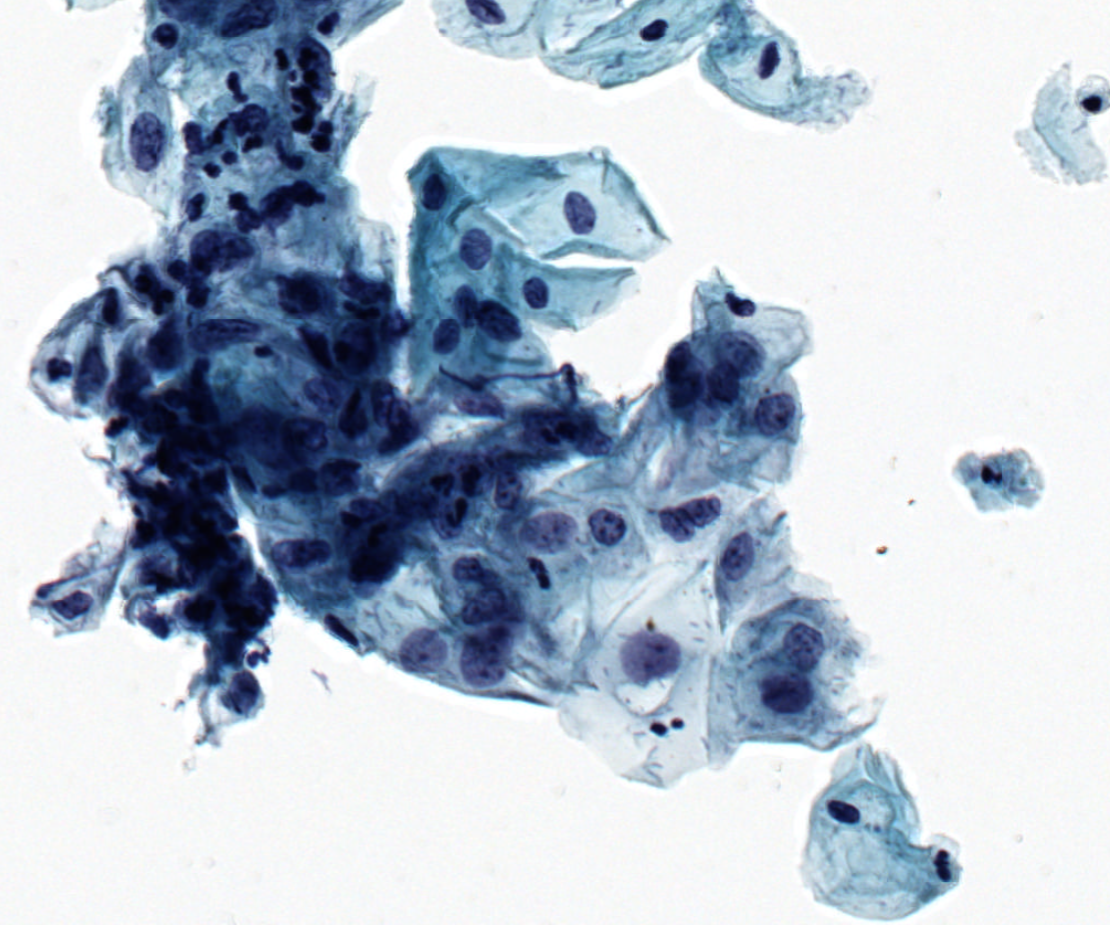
Cervical Pap test under the microscope.
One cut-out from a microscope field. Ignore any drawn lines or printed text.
Interpretation: low-grade squamous intraepithelial lesion (LSIL).